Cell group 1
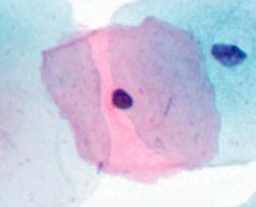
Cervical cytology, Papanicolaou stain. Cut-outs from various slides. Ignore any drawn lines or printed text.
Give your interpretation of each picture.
Interpretation: superficial squamous cell(s).
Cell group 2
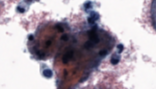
This shows Gardnerella vaginalis.
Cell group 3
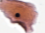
Read as superficial squamous cell(s).
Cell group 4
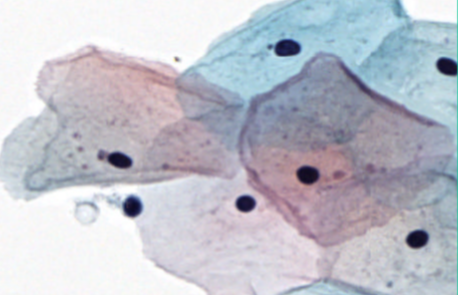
This shows superficial squamous cell(s).
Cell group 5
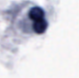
This shows polymorphonuclear neutrophil(s).